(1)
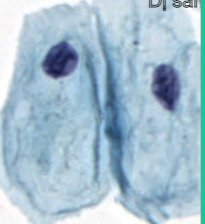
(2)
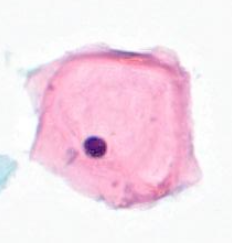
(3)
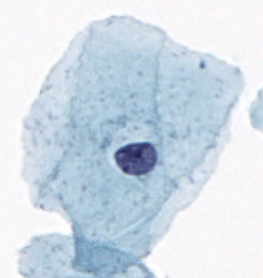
Cervical Pap test under the microscope.
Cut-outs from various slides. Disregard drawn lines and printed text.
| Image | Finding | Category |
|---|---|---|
| 1 | intermediate squamous cell(s) | normal cellular component |
| 2 | superficial squamous cell(s) | normal cellular component |
| 3 | intermediate squamous cell(s) | normal cellular component |